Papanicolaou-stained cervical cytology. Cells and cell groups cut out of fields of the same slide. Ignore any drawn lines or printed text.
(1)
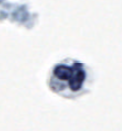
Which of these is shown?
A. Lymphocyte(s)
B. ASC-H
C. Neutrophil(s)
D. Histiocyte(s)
C. Neutrophil(s)
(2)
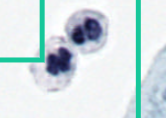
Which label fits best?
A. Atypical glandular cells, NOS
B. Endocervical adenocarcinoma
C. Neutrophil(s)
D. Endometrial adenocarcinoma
C. Neutrophil(s)
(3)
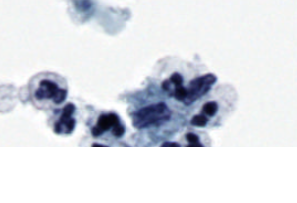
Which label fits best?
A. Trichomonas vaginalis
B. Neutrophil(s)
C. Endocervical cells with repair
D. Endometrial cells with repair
B. Neutrophil(s)